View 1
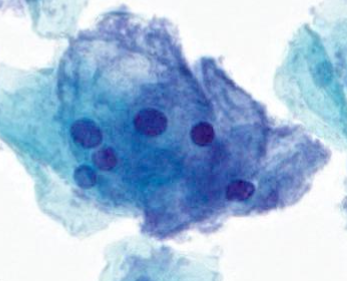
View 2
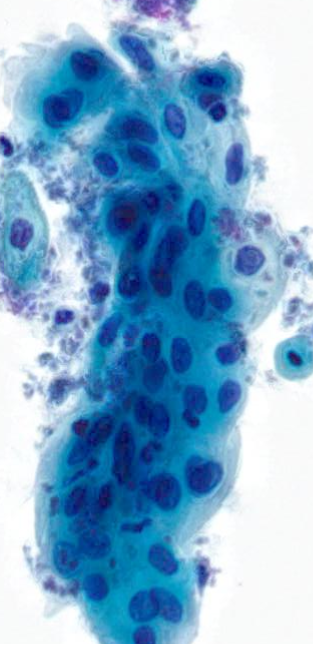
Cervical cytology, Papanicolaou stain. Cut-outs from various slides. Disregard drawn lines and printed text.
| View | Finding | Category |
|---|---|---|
| 1 | Gardnerella vaginalis (shift in flora suggestive of bacterial vaginosis) | organism |
| 2 | squamous metaplasia | non-neoplastic finding |